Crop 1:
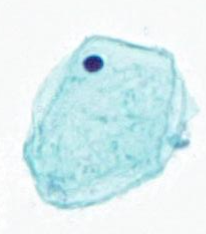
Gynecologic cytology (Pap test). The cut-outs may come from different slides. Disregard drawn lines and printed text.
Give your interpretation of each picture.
Superficial squamous cell(s). Category: normal cellular component.
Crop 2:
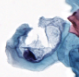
Seen here: low-grade squamous intraepithelial lesion (LSIL) (category: epithelial cell abnormality, squamous).
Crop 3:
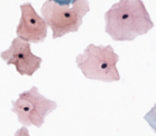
The finding here is superficial squamous cell(s).
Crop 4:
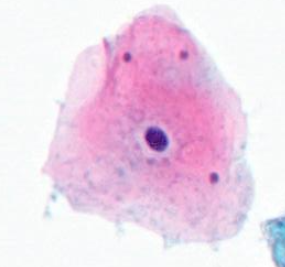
Interpretation: superficial squamous cell(s).
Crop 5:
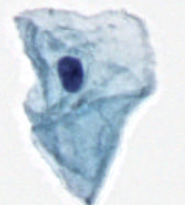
The finding here is intermediate squamous cell(s).